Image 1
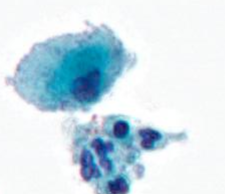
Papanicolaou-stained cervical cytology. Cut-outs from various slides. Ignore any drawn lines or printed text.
{"finding": "Gardnerella vaginalis", "category": "organism"}
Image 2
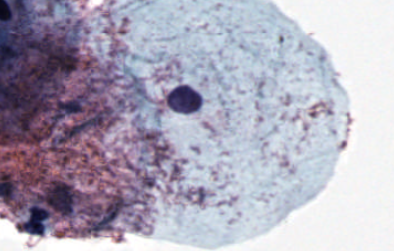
{"finding": "intermediate squamous cell(s)", "category": "normal cellular component"}
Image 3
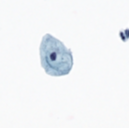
{"finding": "intermediate squamous cell(s)", "category": "normal cellular component"}
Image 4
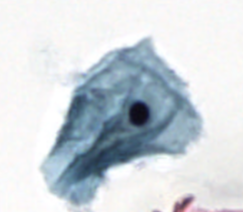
{"finding": "superficial squamous cell(s)", "category": "normal cellular component"}